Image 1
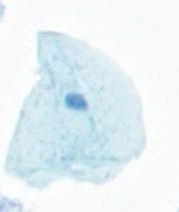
Pap test, light microscopy.
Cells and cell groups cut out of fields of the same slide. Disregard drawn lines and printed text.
Finding: intermediate squamous cell(s)
Category: normal cellular component
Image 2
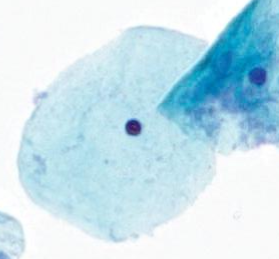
Finding: superficial squamous cell(s)
Category: normal cellular component
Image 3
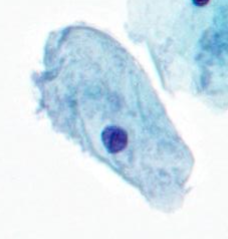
Finding: intermediate squamous cell(s)
Category: normal cellular component
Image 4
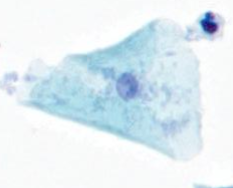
Finding: intermediate squamous cell(s)
Category: normal cellular component
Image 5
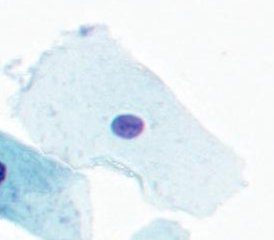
Finding: intermediate squamous cell(s)
Category: normal cellular component
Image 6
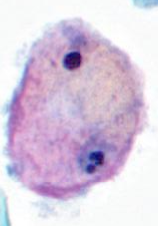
Finding: superficial squamous cell(s)
Category: normal cellular component
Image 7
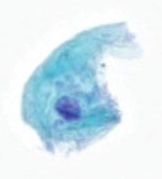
Finding: Gardnerella vaginalis
Category: organism
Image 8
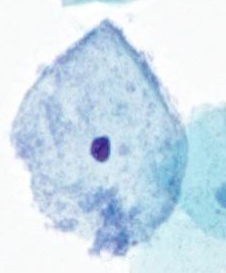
Finding: Gardnerella vaginalis
Category: organism